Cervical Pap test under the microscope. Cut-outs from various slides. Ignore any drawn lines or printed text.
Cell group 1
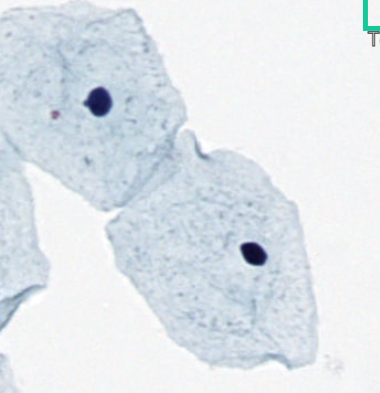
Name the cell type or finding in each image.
Read as superficial squamous cell(s).
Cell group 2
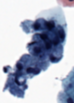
The finding here is endocervical glandular cell(s).
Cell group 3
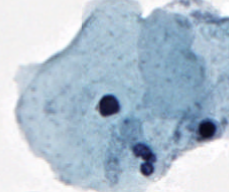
Superficial squamous cell(s).
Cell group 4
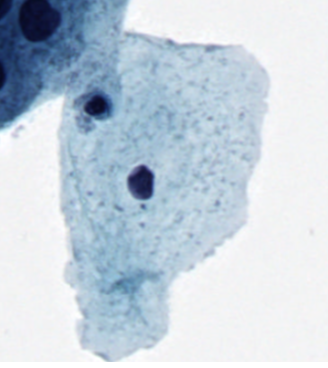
This shows superficial squamous cell(s).
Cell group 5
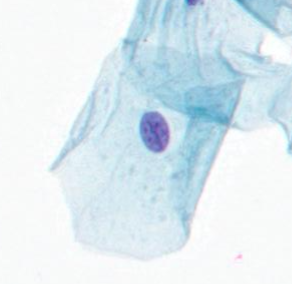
Intermediate squamous cell(s).
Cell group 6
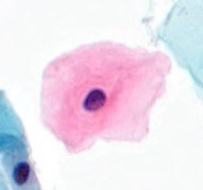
This shows superficial squamous cell(s).